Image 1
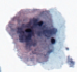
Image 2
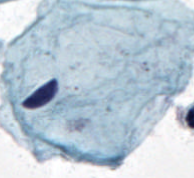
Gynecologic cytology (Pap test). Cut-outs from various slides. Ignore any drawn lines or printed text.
{"image_1": "Gardnerella vaginalis", "image_2": "intermediate squamous cell(s)"}